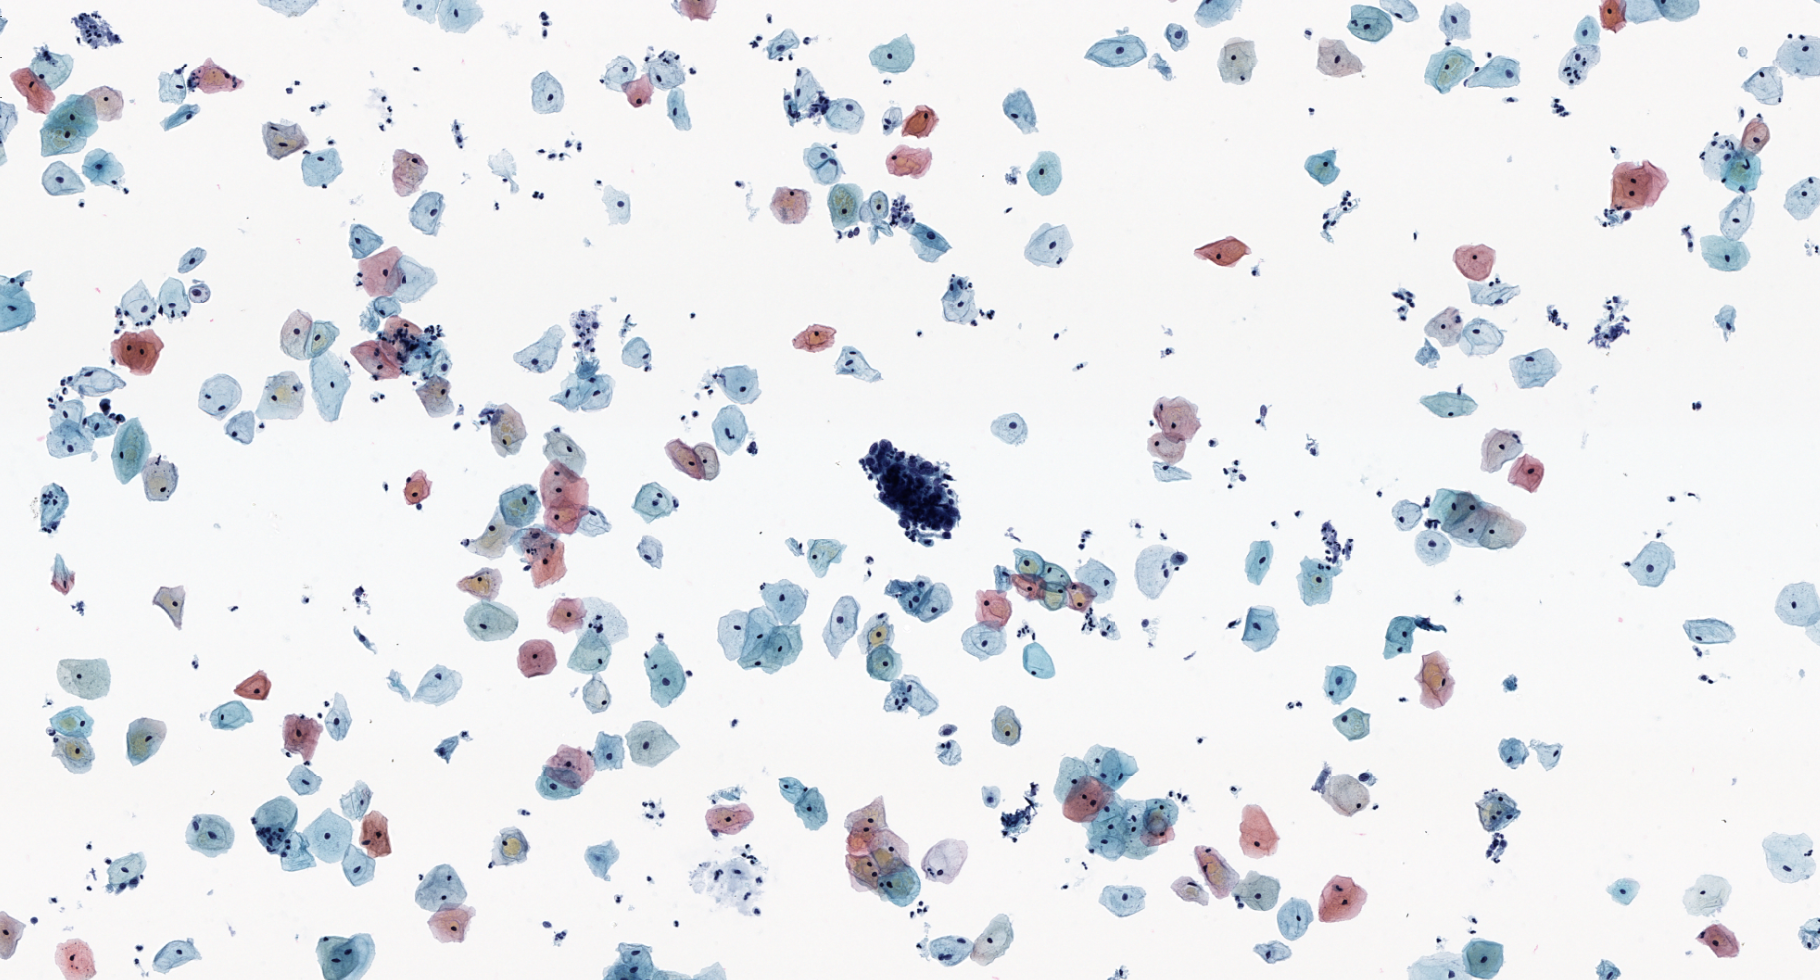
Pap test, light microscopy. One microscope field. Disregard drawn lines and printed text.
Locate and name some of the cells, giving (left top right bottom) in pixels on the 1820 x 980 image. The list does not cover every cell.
Superficial squamous cell(s) at (10 57 65 120)
Superficial squamous cell(s) at (51 929 107 980)
Superficial squamous cell(s) at (107 319 171 376)
Superficial squamous cell(s) at (233 664 280 704)
Superficial squamous cell(s) at (281 704 328 764)
Superficial squamous cell(s) at (351 237 411 309)
Superficial squamous cell(s) at (357 805 398 865)
Superficial squamous cell(s) at (386 136 435 205)
Superficial squamous cell(s) at (395 461 439 511)
Superficial squamous cell(s) at (454 559 506 604)
Superficial squamous cell(s) at (512 629 560 685)
Superficial squamous cell(s) at (536 449 591 540)
Superficial squamous cell(s) at (701 793 758 841)
Superficial squamous cell(s) at (764 174 814 230)
Superficial squamous cell(s) at (780 310 846 360)
Superficial squamous cell(s) at (840 787 919 900)
High-grade squamous intraepithelial lesion (HSIL) at (849 438 974 547)
Superficial squamous cell(s) at (895 97 944 147)
Superficial squamous cell(s) at (970 578 1012 635)
Superficial squamous cell(s) at (1143 394 1206 471)
Superficial squamous cell(s) at (1185 224 1274 281)
Superficial squamous cell(s) at (1232 795 1285 879)
Superficial squamous cell(s) at (1317 868 1372 925)
Superficial squamous cell(s) at (1415 645 1465 713)
Superficial squamous cell(s) at (1447 234 1503 284)
Superficial squamous cell(s) at (1504 445 1555 496)
Superficial squamous cell(s) at (1604 152 1675 224)